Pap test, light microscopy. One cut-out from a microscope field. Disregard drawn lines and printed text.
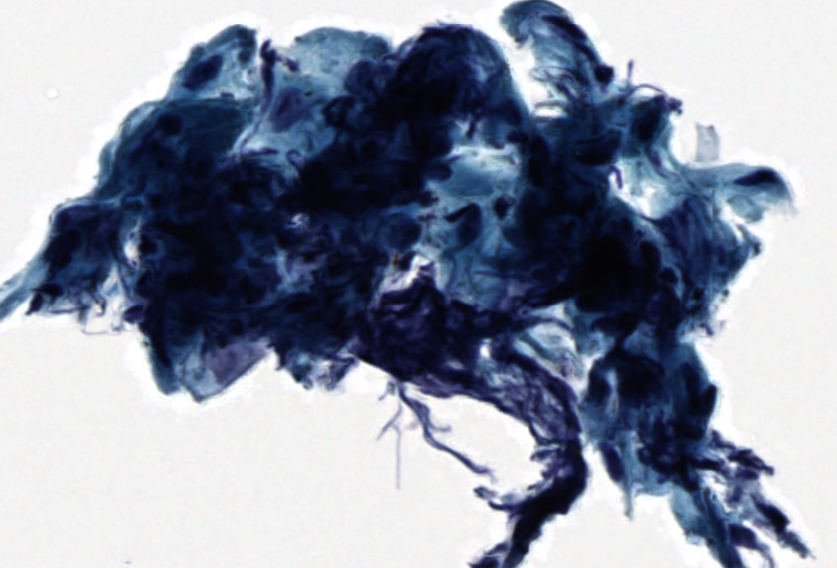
{"finding": "squamous cell(s) with repair", "category": "non-neoplastic finding"}